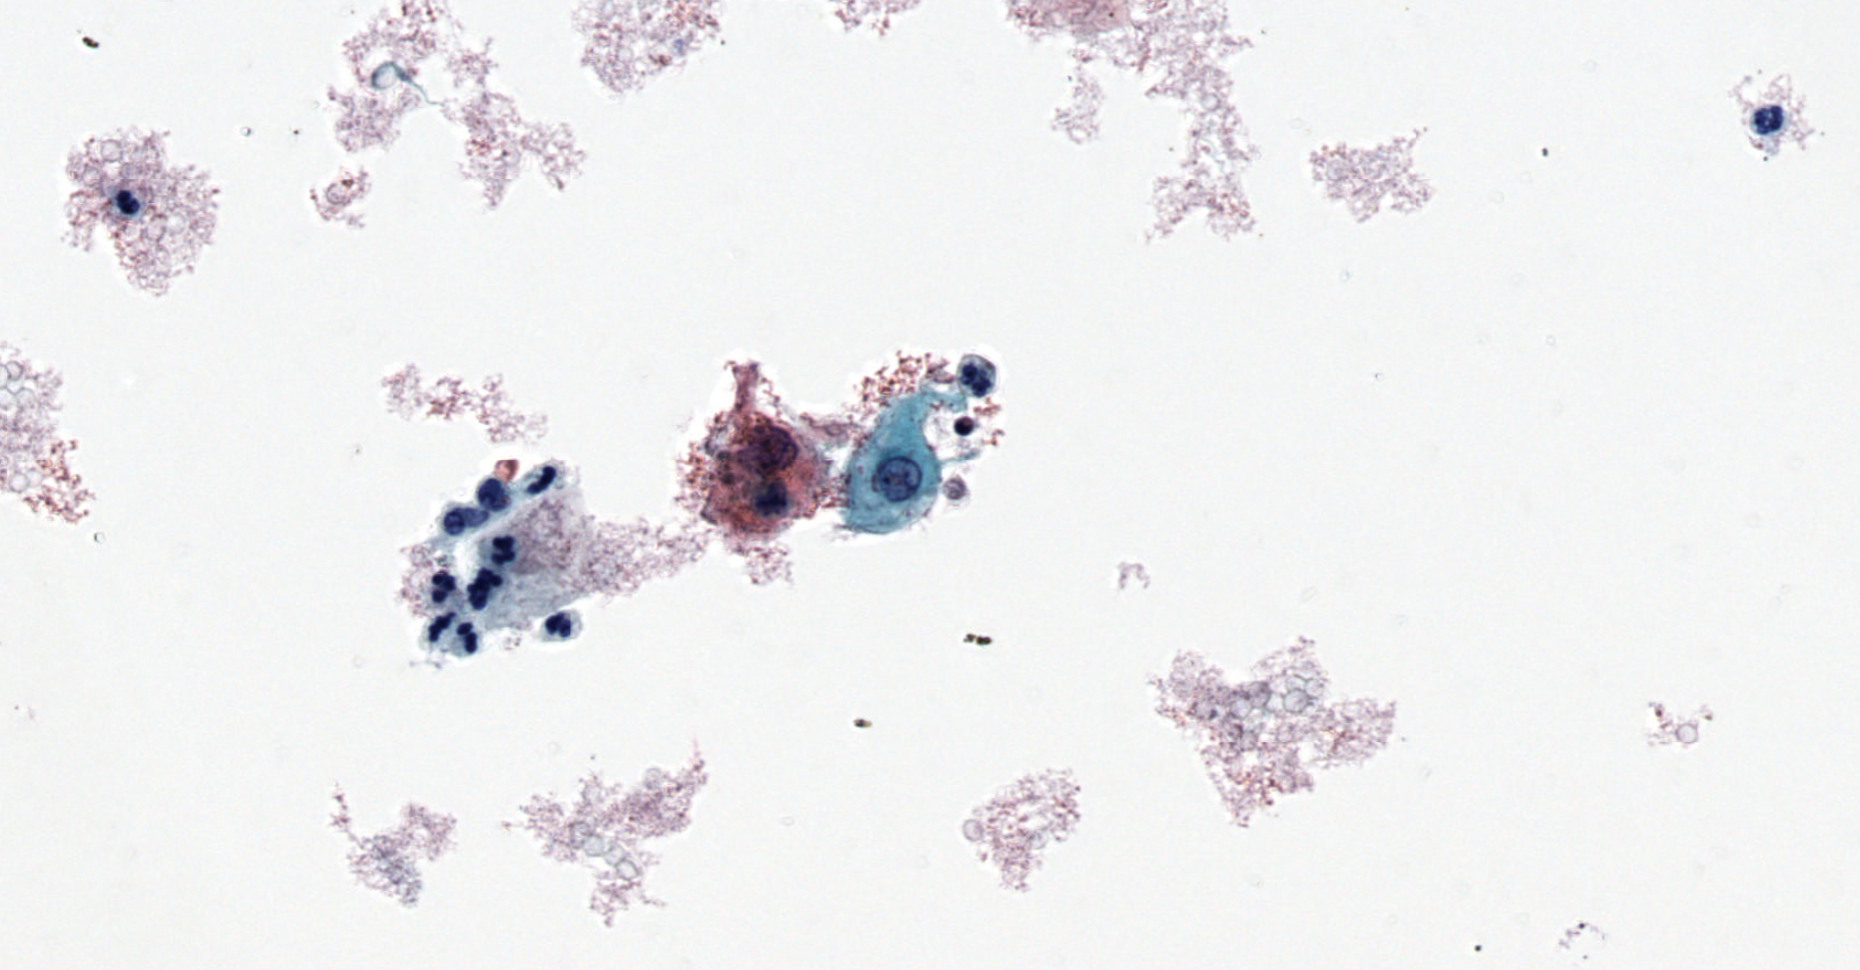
Cervical Pap test under the microscope.
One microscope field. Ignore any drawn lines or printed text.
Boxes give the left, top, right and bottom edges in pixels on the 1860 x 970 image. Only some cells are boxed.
Atypical squamous cells, cannot exclude HSIL (ASC-H) at left=292, top=405, right=611, bottom=726
Squamous cell carcinoma (SCC) at left=656, top=301, right=1050, bottom=669